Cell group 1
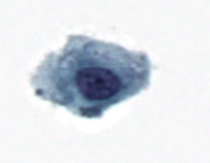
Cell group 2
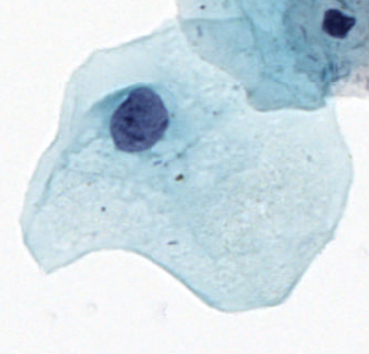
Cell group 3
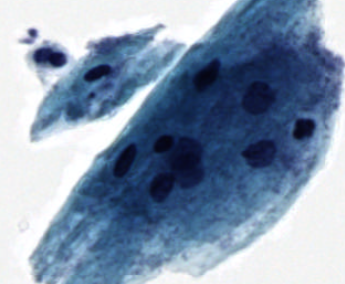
Gynecologic cytology (Pap test).
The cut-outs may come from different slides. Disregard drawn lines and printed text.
Cell group 1: parabasal cell(s)
Cell group 2: ASC-US
Cell group 3: superficial squamous cell(s)